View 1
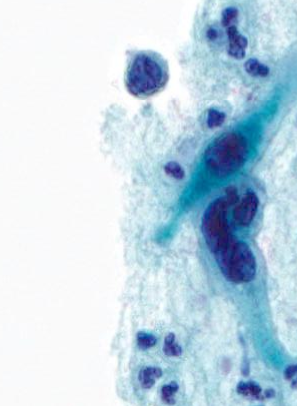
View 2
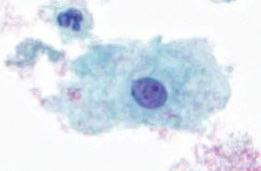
Cervical Pap test under the microscope.
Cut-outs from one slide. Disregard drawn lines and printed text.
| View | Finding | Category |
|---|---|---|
| 1 | squamous cell carcinoma (SCC) | epithelial cell abnormality, squamous |
| 2 | Gardnerella vaginalis | organism |